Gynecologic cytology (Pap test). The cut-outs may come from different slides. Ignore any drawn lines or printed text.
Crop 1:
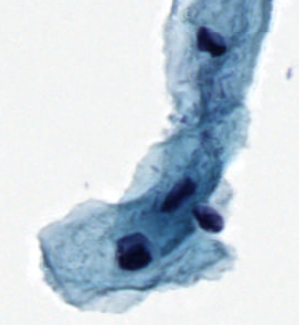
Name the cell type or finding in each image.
This shows intermediate squamous cell(s).
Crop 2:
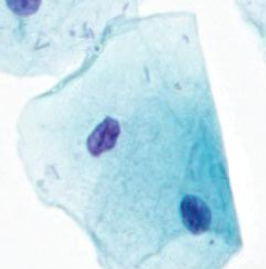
Read as superficial squamous cell(s).
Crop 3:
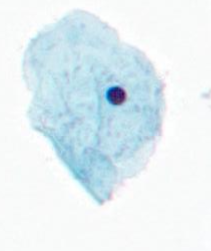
Superficial squamous cell(s).